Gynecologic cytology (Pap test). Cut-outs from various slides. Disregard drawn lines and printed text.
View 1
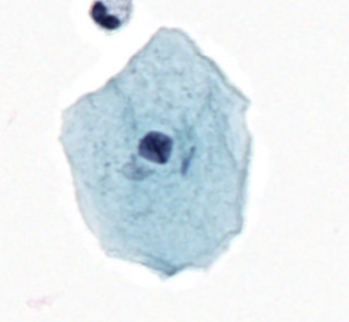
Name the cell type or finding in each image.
Intermediate squamous cell(s). Category: normal cellular component.
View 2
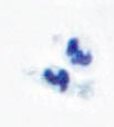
The finding here is polymorphonuclear neutrophil(s).
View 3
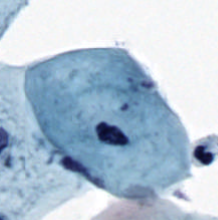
Intermediate squamous cell(s). Category: normal cellular component.
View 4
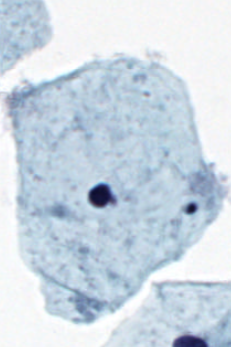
The finding here is superficial squamous cell(s).
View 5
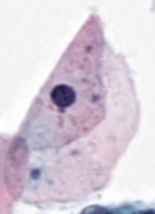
Read as superficial squamous cell(s).
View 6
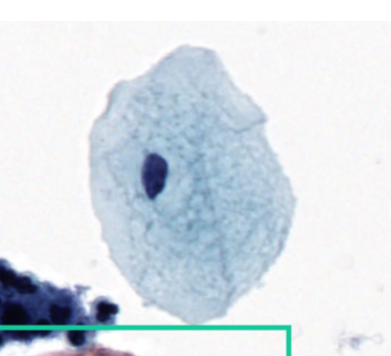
Intermediate squamous cell(s).